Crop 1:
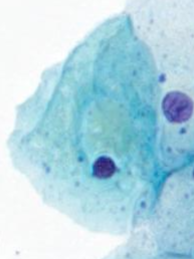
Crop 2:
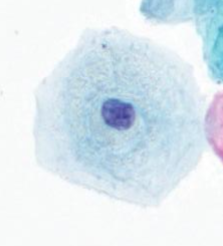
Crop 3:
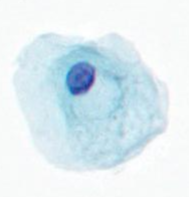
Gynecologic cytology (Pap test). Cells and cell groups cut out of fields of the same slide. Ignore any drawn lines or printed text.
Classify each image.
Crop 1: intermediate squamous cell(s)
Crop 2: intermediate squamous cell(s)
Crop 3: intermediate squamous cell(s)